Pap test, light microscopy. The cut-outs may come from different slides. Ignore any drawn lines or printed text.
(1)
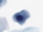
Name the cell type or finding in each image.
Read as parabasal cell(s).
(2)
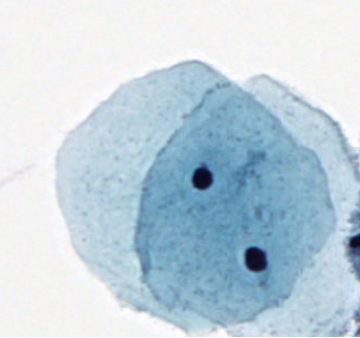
Interpretation: superficial squamous cell(s).
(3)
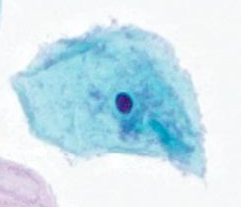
Interpretation: superficial squamous cell(s).